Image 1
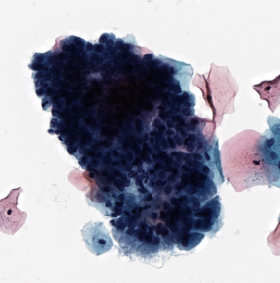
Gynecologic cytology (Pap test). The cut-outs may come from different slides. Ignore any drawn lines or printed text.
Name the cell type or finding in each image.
Interpretation: endocervical glandular cell(s).
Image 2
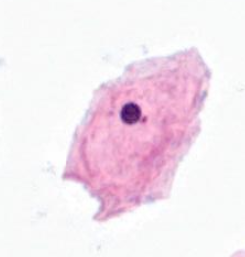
Seen here: superficial squamous cell(s) (category: normal cellular component).
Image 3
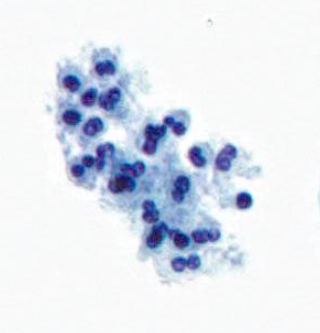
Neutrophil(s).
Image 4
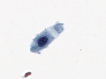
Squamous metaplasia. Category: non-neoplastic finding.
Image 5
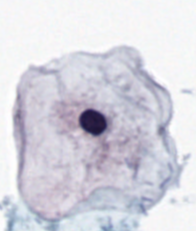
Superficial squamous cell(s). Category: normal cellular component.